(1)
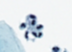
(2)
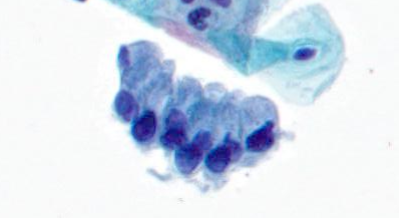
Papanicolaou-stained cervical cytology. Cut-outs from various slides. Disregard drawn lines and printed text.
Image 1: polymorphonuclear neutrophil(s)
Image 2: endocervical cell(s)